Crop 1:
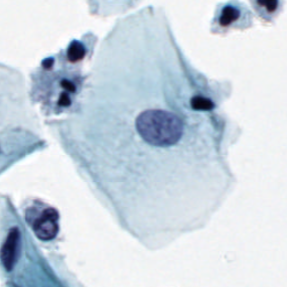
Papanicolaou-stained cervical cytology.
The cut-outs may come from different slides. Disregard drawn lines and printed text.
{"finding": "intermediate squamous cell(s)", "category": "normal cellular component"}
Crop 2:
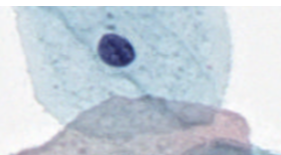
{"finding": "intermediate squamous cell(s)", "category": "normal cellular component"}
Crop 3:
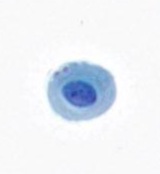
{"finding": "squamous metaplasia", "category": "non-neoplastic finding"}
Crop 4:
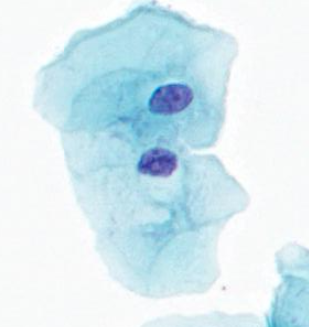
{"finding": "intermediate squamous cell(s)", "category": "normal cellular component"}
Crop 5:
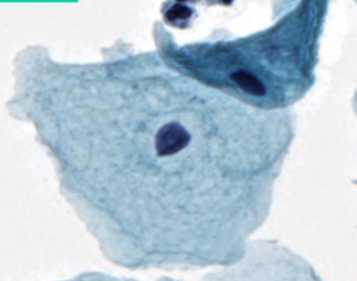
{"finding": "intermediate squamous cell(s)", "category": "normal cellular component"}
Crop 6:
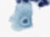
{"finding": "squamous cell(s) with a perinuclear halo"}